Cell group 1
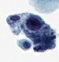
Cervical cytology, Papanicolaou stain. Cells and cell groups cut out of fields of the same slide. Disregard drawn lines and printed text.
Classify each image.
Interpretation: high-grade squamous intraepithelial lesion (HSIL).
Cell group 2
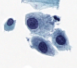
ASC-H. Category: epithelial cell abnormality, squamous.
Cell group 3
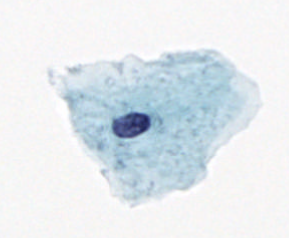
Interpretation: intermediate squamous cell(s).
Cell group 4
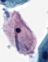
The finding here is superficial squamous cell(s).
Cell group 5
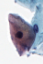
Superficial squamous cell(s).
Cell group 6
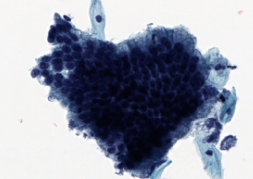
Interpretation: endocervical cell(s).